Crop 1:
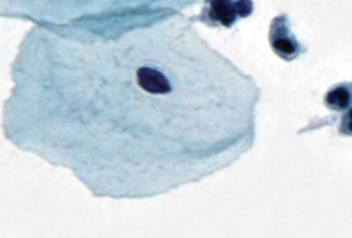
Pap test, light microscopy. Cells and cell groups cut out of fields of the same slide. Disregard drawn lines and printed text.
Seen here: intermediate squamous cell(s) (category: normal cellular component).
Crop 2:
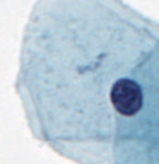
Intermediate squamous cell(s).
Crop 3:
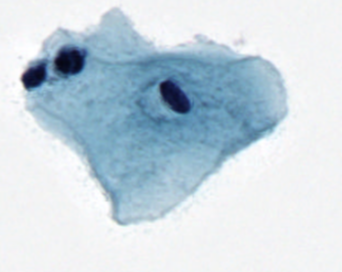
Interpretation: superficial squamous cell(s).
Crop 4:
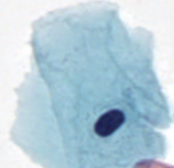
Read as superficial squamous cell(s).
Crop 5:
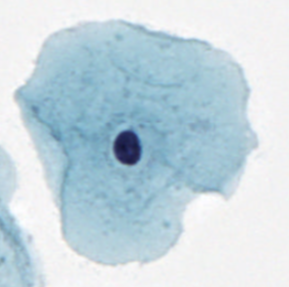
The finding here is intermediate squamous cell(s).